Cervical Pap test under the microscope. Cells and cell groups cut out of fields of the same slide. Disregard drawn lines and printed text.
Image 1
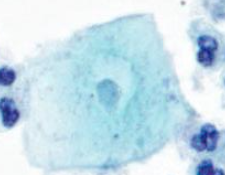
The finding here is superficial squamous cell(s).
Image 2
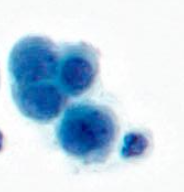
This shows ASC-H.
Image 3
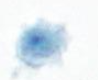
Interpretation: Trichomonas vaginalis.
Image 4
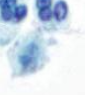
Interpretation: Trichomonas vaginalis.
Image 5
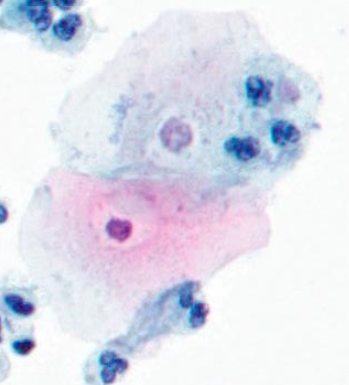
Read as superficial squamous cell(s).